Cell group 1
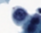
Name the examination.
Cervical Pap test under the microscope.
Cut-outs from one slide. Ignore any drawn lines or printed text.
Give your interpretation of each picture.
Atypical squamous cells, cannot exclude HSIL (ASC-H). Category: epithelial cell abnormality, squamous.
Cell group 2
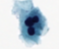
Seen here: atypical squamous cells, cannot exclude HSIL (ASC-H) (category: epithelial cell abnormality, squamous).